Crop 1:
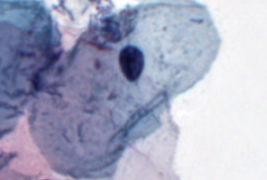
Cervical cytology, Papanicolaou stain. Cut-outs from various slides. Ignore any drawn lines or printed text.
{"finding": "intermediate squamous cell(s)", "category": "normal cellular component"}
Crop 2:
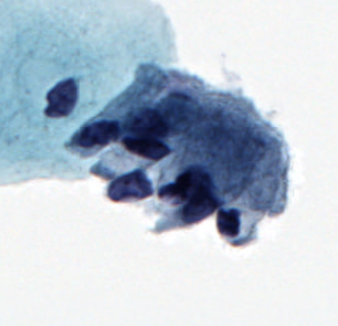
{"finding": "endocervical cell(s)", "category": "normal cellular component"}
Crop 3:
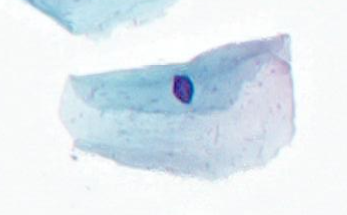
{"finding": "superficial squamous cell(s)", "category": "normal cellular component"}
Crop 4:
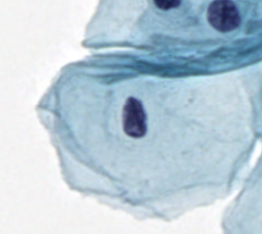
{"finding": "intermediate squamous cell(s)", "category": "normal cellular component"}